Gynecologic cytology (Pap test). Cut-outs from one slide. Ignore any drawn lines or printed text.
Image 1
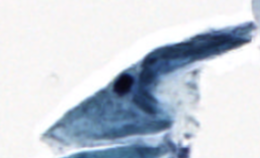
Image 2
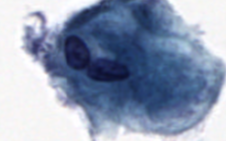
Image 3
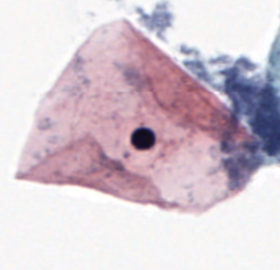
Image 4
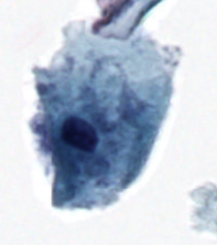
Image 1: intermediate squamous cell(s)
Image 2: atypical squamous cells of undetermined significance (ASC-US)
Image 3: superficial squamous cell(s)
Image 4: Gardnerella vaginalis (shift in flora suggestive of bacterial vaginosis)